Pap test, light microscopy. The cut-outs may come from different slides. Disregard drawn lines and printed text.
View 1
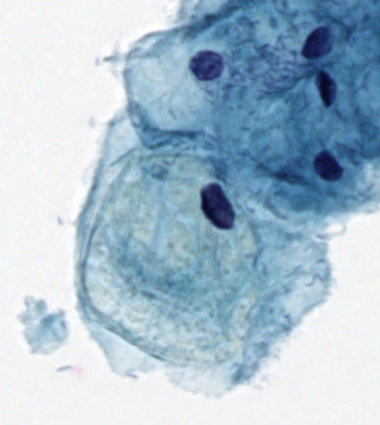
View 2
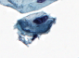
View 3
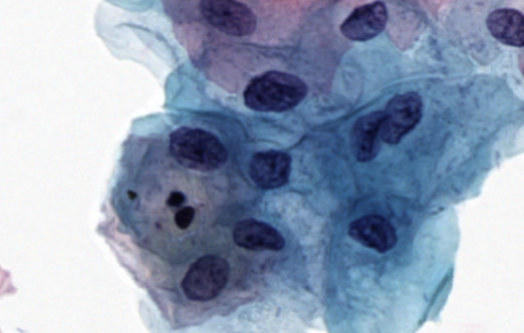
{"view_1": "intermediate squamous cell(s)", "view_2": "ASC-US", "view_3": "ASC-US"}